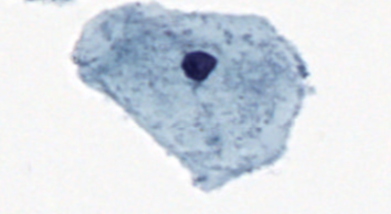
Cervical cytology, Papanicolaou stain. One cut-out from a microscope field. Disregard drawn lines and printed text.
{"finding": "Gardnerella vaginalis", "category": "organism"}